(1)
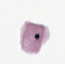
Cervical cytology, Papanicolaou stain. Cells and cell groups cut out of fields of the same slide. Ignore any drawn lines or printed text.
Finding: superficial squamous cell(s)
Category: normal cellular component
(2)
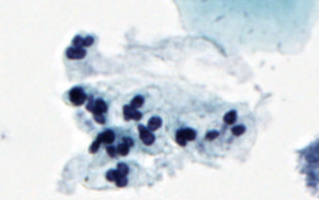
Finding: neutrophil(s)
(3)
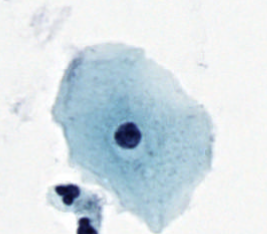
Finding: intermediate squamous cell(s)
Category: normal cellular component